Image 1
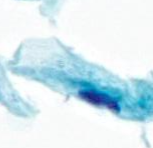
Papanicolaou-stained cervical cytology.
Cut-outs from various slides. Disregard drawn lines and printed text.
{"finding": "superficial squamous cell(s)", "category": "normal cellular component"}
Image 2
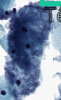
{"finding": "Gardnerella vaginalis", "category": "organism"}